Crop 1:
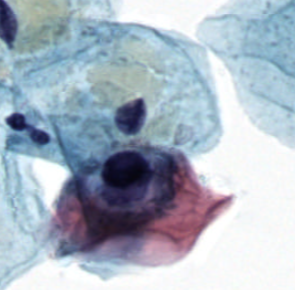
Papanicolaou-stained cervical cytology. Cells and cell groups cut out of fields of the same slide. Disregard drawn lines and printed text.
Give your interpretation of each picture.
Atypical squamous cells of undetermined significance (ASC-US). Category: epithelial cell abnormality, squamous.
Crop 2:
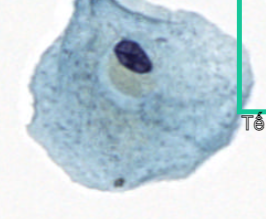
Read as intermediate squamous cell(s).